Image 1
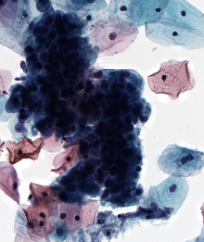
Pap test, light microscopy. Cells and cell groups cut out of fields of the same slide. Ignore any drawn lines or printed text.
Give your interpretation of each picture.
Endocervical cell(s). Category: normal cellular component.
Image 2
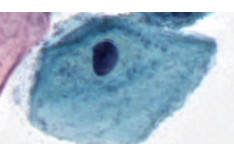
Read as intermediate squamous cell(s).
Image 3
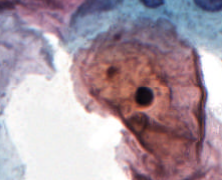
Interpretation: superficial squamous cell(s).
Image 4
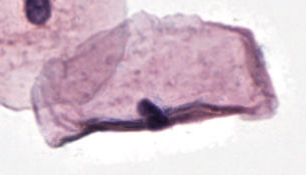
This shows superficial squamous cell(s).